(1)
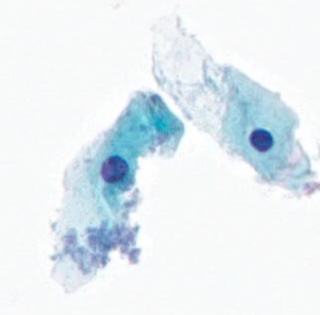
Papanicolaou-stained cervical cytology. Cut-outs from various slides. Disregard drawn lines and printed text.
Finding: intermediate squamous cell(s)
Category: normal cellular component
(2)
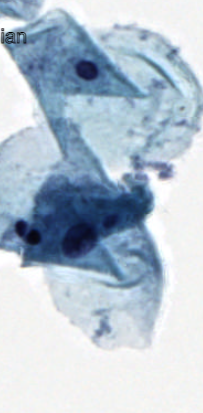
Finding: intermediate squamous cell(s)
Category: normal cellular component